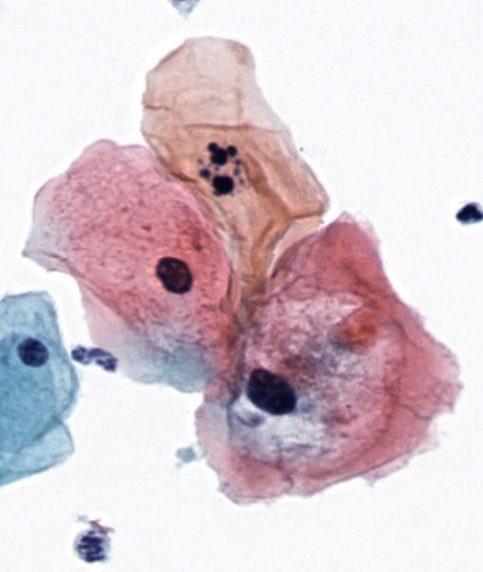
Cervical cytology, Papanicolaou stain.
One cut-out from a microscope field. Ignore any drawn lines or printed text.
Finding: low-grade squamous intraepithelial lesion (LSIL)
Category: epithelial cell abnormality, squamous